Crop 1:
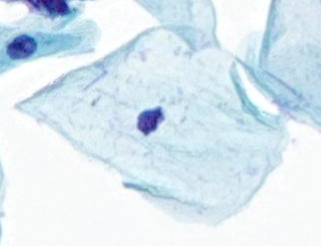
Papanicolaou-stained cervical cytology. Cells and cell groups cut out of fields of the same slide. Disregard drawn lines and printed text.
This shows atypical squamous cells of undetermined significance (ASC-US).
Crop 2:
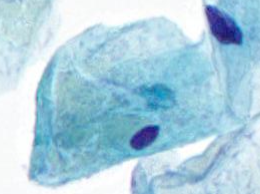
Interpretation: atypical squamous cells of undetermined significance (ASC-US).
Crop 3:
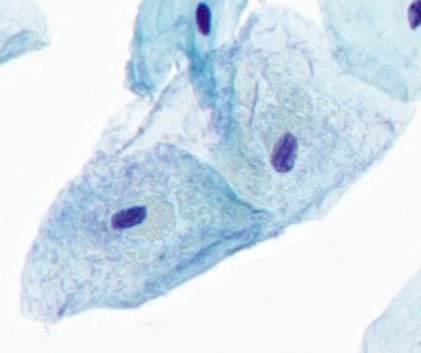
Seen here: atypical squamous cells of undetermined significance (ASC-US) (category: epithelial cell abnormality, squamous).